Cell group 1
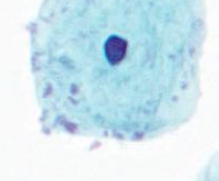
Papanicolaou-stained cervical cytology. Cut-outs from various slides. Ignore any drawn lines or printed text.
Finding: shift in flora suggestive of bacterial vaginosis
Category: organism
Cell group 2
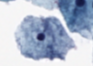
Finding: shift in flora suggestive of bacterial vaginosis
Category: organism
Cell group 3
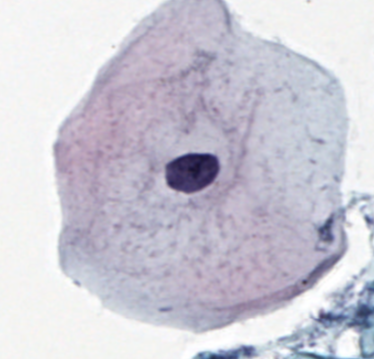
Finding: superficial squamous cell(s)
Category: normal cellular component
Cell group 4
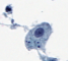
Finding: squamous metaplasia
Category: non-neoplastic finding
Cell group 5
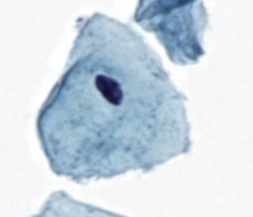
Finding: intermediate squamous cell(s)
Category: normal cellular component
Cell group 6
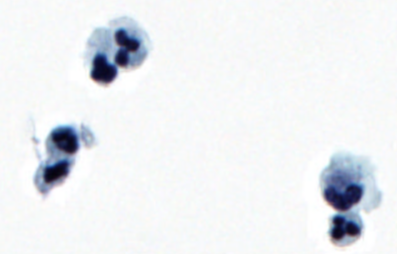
Finding: neutrophil(s)
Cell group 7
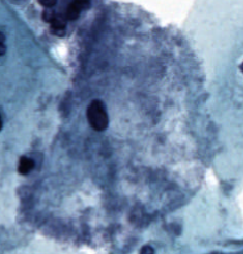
Finding: shift in flora suggestive of bacterial vaginosis
Category: organism
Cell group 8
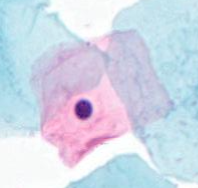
Finding: superficial squamous cell(s)
Category: normal cellular component